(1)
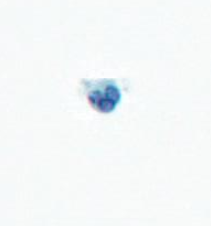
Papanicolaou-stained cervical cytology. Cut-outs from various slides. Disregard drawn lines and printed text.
The finding here is neutrophil(s).
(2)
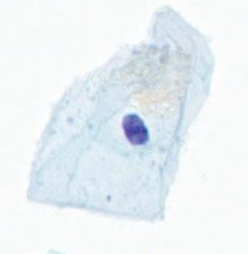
Intermediate squamous cell(s).
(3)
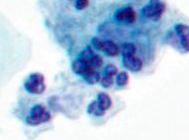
Read as neutrophil(s).
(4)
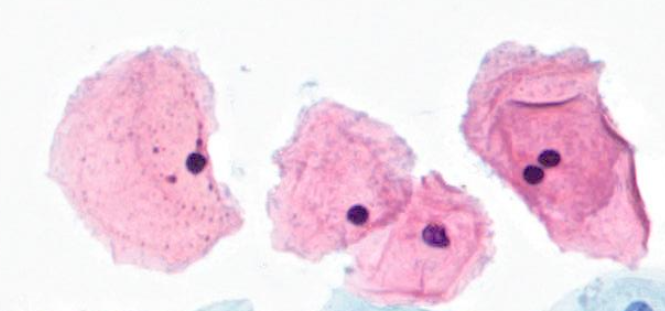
This shows superficial squamous cell(s).